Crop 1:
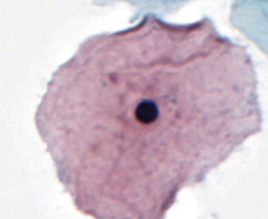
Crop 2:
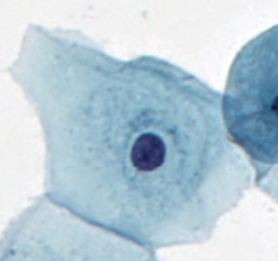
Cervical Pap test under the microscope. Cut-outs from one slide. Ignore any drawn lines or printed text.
Crop 1: superficial squamous cell(s)
Crop 2: intermediate squamous cell(s)